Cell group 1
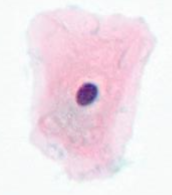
Cervical cytology, Papanicolaou stain.
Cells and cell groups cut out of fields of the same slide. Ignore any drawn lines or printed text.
Superficial squamous cell(s). Category: normal cellular component.
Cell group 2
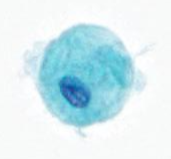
The finding here is parabasal cell(s).
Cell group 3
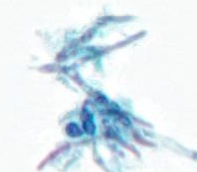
Read as fungal organisms morphologically consistent with Candida spp.
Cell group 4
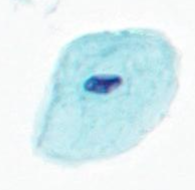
This shows intermediate squamous cell(s).
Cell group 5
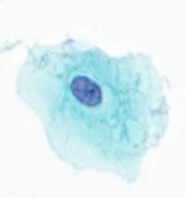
Seen here: intermediate squamous cell(s) (category: normal cellular component).